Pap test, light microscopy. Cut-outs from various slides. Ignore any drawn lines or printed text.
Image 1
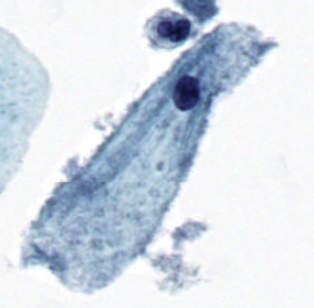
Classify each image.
This shows shift in flora suggestive of bacterial vaginosis.
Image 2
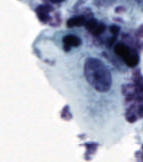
Intermediate squamous cell(s).
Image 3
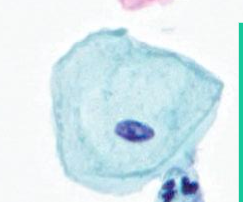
Intermediate squamous cell(s).
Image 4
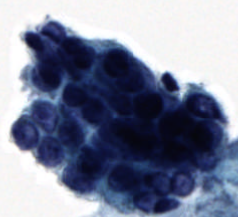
Interpretation: endometrial cells.
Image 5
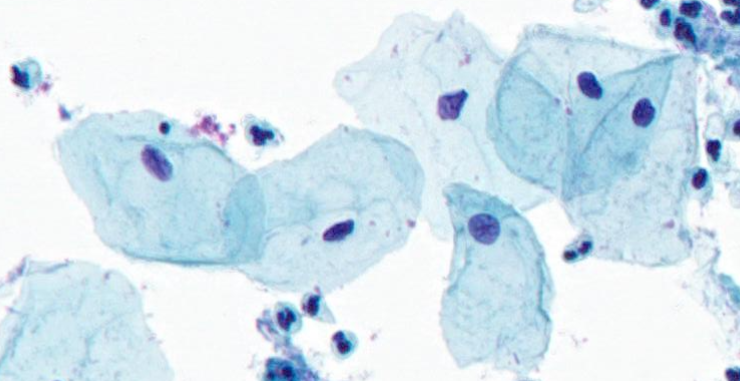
The finding here is intermediate squamous cell(s).
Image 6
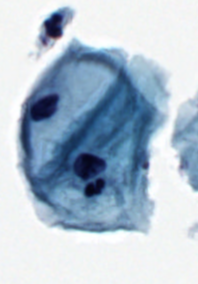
Interpretation: intermediate squamous cell(s).
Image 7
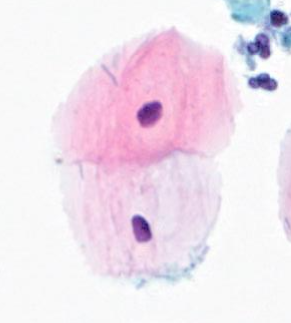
Seen here: superficial squamous cell(s) (category: normal cellular component).
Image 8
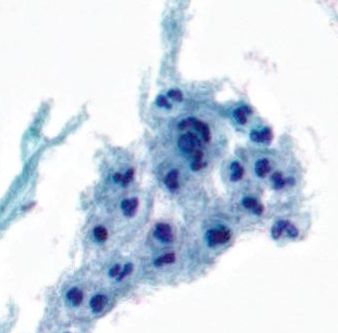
The finding here is neutrophil(s).